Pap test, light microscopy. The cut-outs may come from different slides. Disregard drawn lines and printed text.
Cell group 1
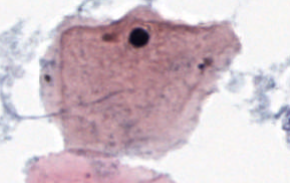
Superficial squamous cell(s).
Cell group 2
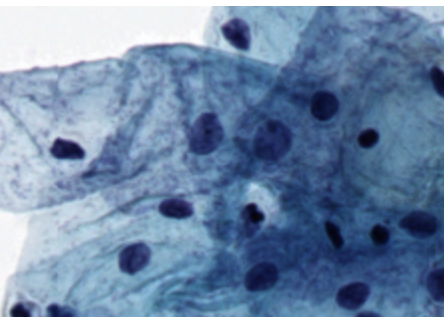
Shift in flora suggestive of bacterial vaginosis. Category: organism.
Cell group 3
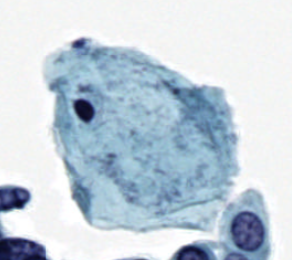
The finding here is superficial squamous cell(s).
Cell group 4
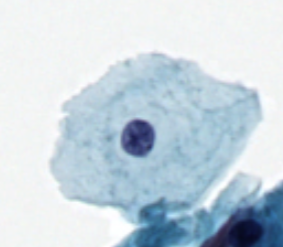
This shows intermediate squamous cell(s).